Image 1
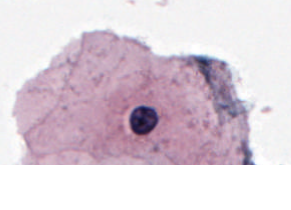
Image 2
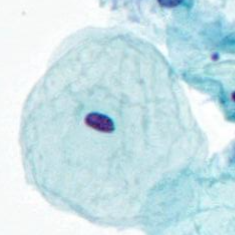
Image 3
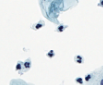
Cervical Pap test under the microscope.
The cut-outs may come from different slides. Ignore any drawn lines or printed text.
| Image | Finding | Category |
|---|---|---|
| 1 | superficial squamous cell(s) | normal cellular component |
| 2 | superficial squamous cell(s) | normal cellular component |
| 3 | polymorphonuclear neutrophil(s) | - |